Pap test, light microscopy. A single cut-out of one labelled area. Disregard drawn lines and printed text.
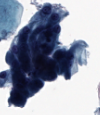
Read as atypical squamous cells, cannot exclude HSIL (ASC-H).